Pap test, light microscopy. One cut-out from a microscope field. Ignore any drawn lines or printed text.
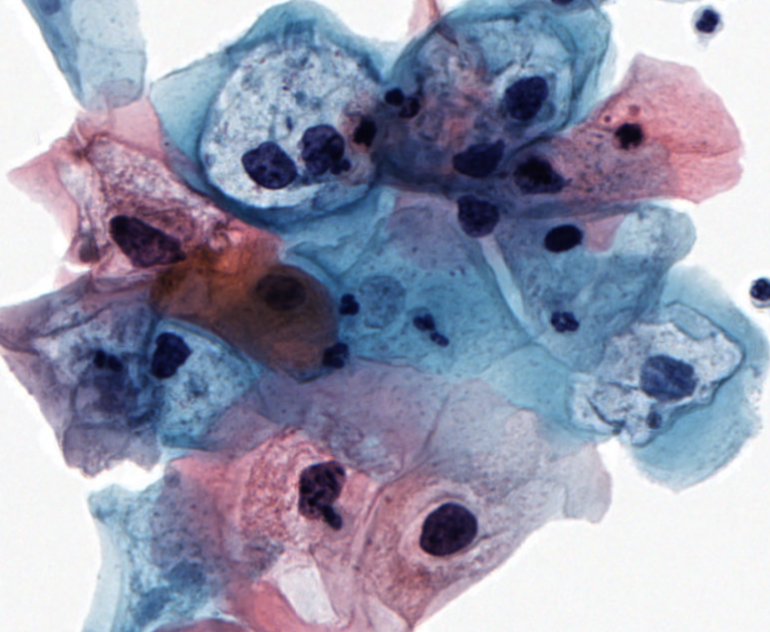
Read as LSIL.